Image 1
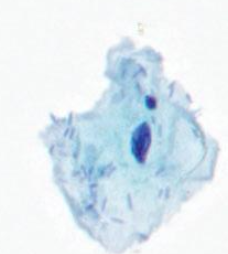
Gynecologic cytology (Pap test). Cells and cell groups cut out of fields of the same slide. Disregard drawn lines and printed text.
Finding: intermediate squamous cell(s)
Category: normal cellular component
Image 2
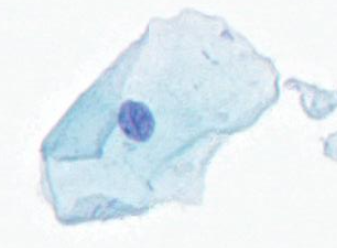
Finding: intermediate squamous cell(s)
Category: normal cellular component
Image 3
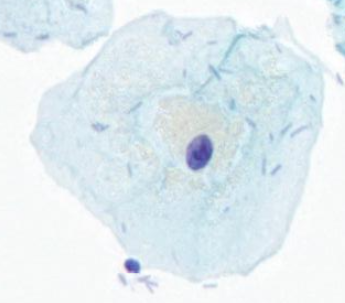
Finding: superficial squamous cell(s)
Category: normal cellular component
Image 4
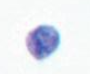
Finding: lymphocyte(s)
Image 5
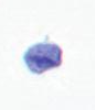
Finding: lymphocyte(s)
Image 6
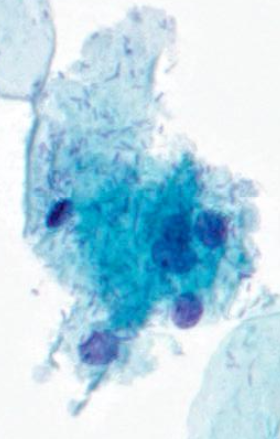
Finding: intermediate squamous cell(s)
Category: normal cellular component
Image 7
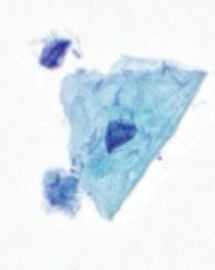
Finding: intermediate squamous cell(s)
Category: normal cellular component
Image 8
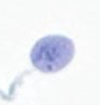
Finding: lymphocyte(s)